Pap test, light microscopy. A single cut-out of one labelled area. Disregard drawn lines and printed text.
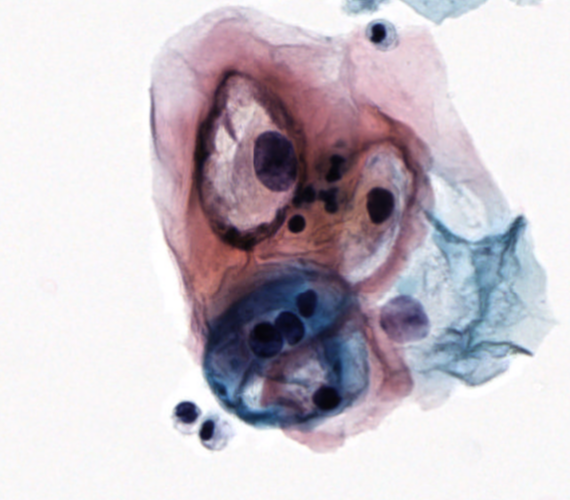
The finding here is low-grade squamous intraepithelial lesion (LSIL).